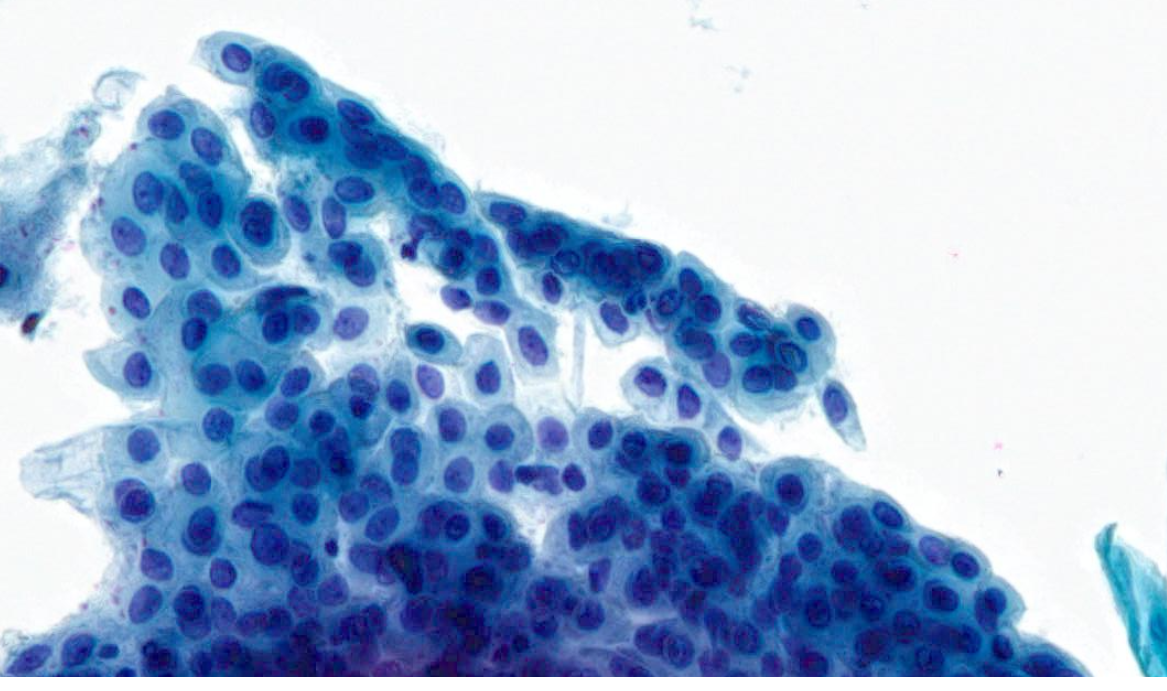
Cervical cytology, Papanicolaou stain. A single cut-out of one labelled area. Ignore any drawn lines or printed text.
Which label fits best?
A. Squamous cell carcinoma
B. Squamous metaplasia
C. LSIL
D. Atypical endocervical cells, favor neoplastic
B. Squamous metaplasia